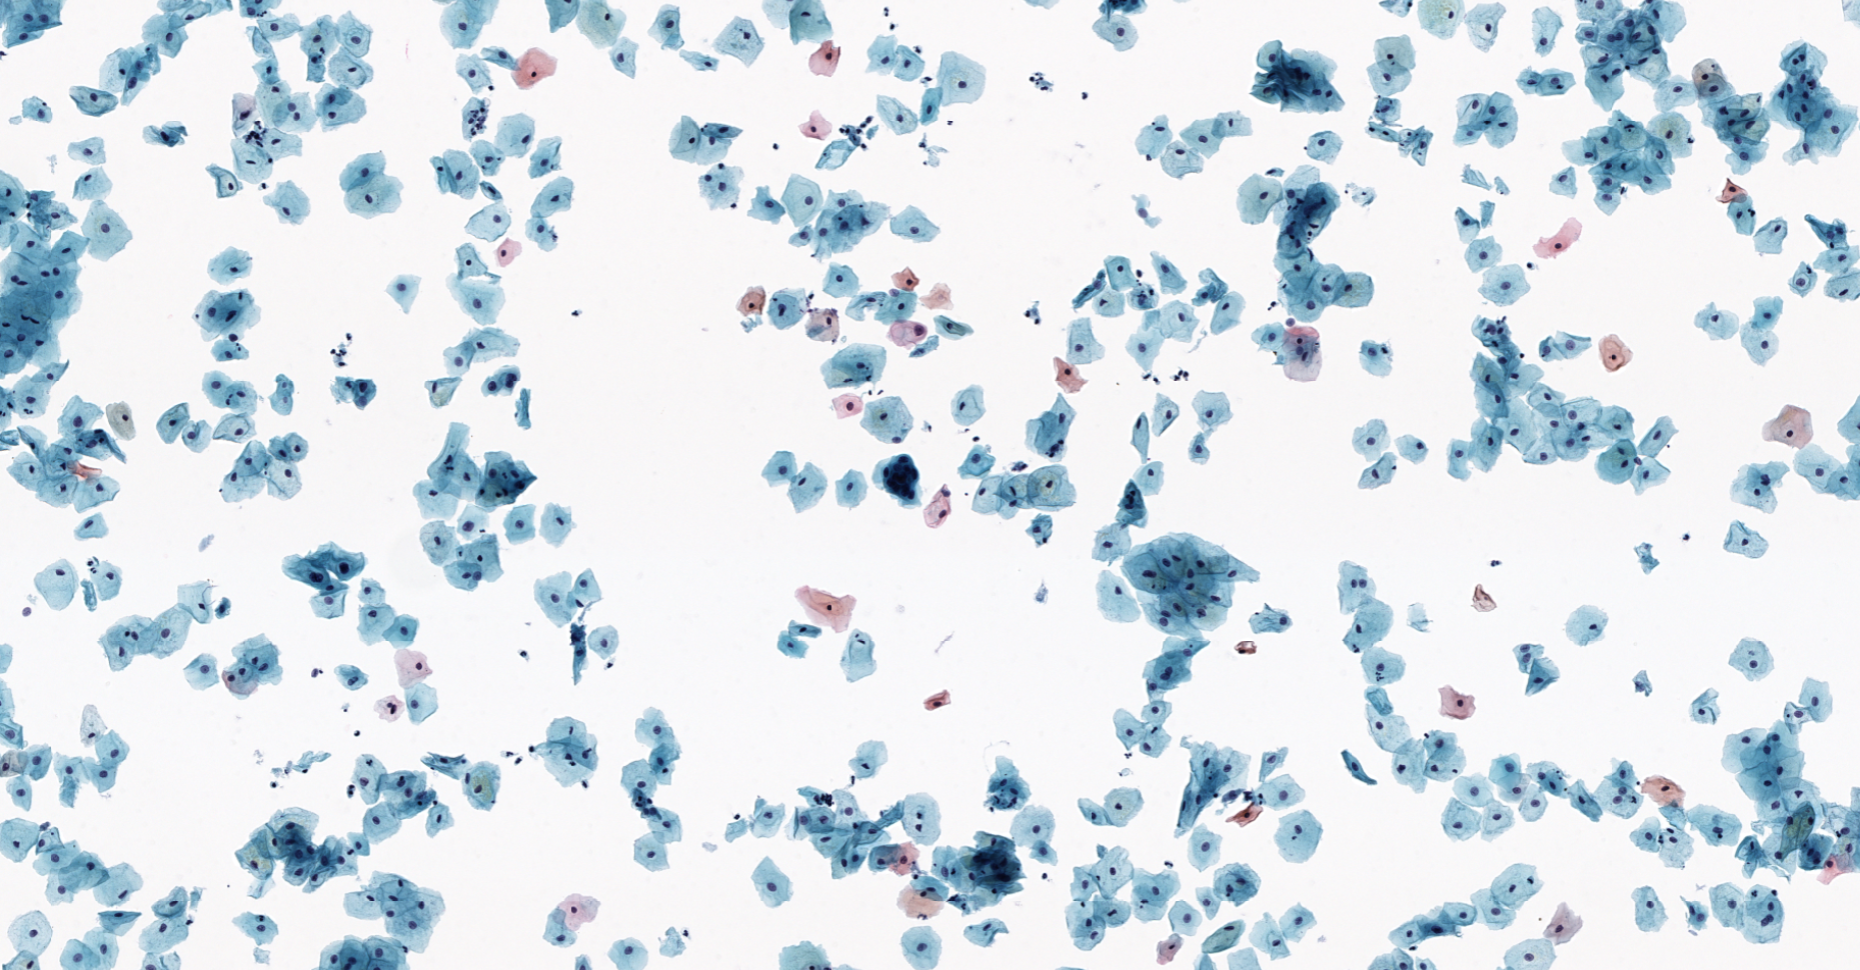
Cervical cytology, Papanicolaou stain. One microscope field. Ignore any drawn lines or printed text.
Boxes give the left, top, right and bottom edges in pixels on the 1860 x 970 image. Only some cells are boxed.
1. Atypical squamous cells of undetermined significance (ASC-US): left=859, top=440, right=972, bottom=543